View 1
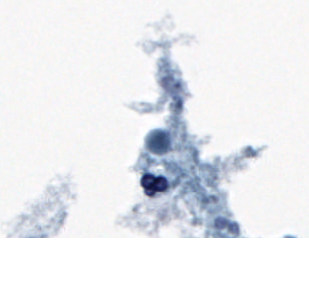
Pap test, light microscopy.
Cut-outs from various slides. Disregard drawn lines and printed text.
{"finding": "Trichomonas vaginalis", "category": "organism"}
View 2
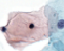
{"finding": "superficial squamous cell(s)", "category": "normal cellular component"}
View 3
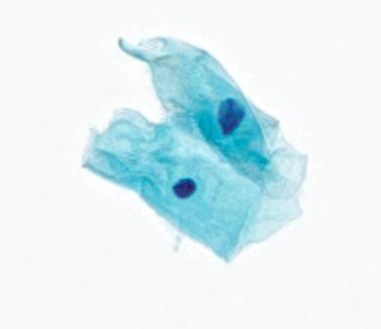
{"finding": "intermediate squamous cell(s)", "category": "normal cellular component"}
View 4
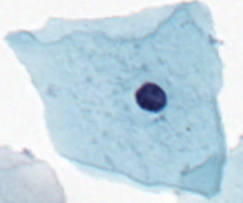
{"finding": "intermediate squamous cell(s)", "category": "normal cellular component"}
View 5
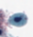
{"finding": "parabasal cell(s)", "category": "normal cellular component"}